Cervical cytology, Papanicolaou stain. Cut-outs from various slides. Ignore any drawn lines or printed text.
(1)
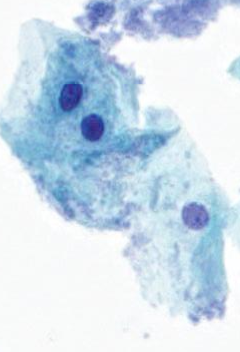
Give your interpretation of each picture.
Interpretation: Gardnerella vaginalis (shift in flora suggestive of bacterial vaginosis).
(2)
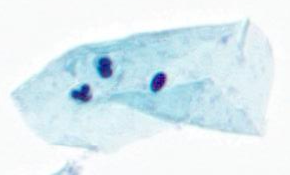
Interpretation: intermediate squamous cell(s).
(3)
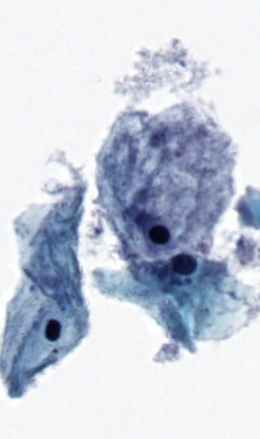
The finding here is Gardnerella vaginalis (shift in flora suggestive of bacterial vaginosis).
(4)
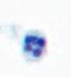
Neutrophil(s).
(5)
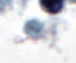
Trichomonas vaginalis. Category: organism.